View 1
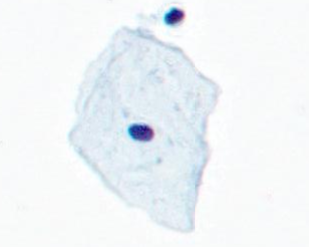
Cervical cytology, Papanicolaou stain.
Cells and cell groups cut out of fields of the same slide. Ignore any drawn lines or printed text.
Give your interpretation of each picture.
The finding here is superficial squamous cell(s).
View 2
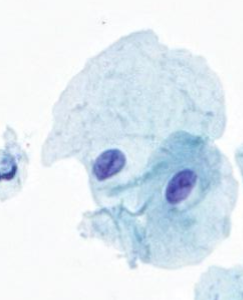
Seen here: intermediate squamous cell(s) (category: normal cellular component).
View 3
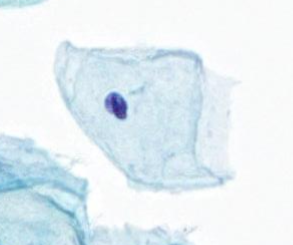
Read as superficial squamous cell(s).